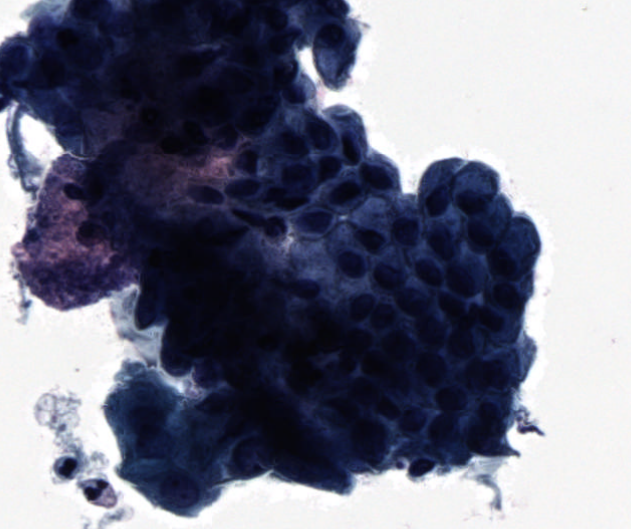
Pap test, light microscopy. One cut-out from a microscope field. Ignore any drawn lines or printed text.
Finding: endocervical cell(s)
Category: normal cellular component